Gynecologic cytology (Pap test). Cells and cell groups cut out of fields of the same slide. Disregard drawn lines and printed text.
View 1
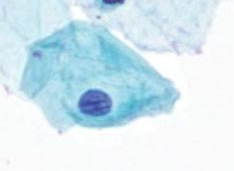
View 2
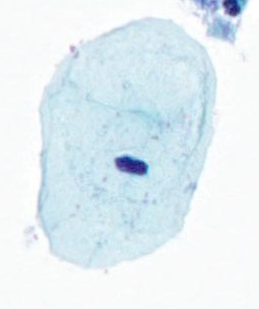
View 1: intermediate squamous cell(s)
View 2: superficial squamous cell(s)